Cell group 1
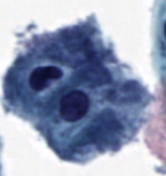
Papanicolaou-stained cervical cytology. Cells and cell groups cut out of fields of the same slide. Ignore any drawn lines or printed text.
Finding: shift in flora suggestive of bacterial vaginosis
Category: organism
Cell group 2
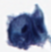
Finding: shift in flora suggestive of bacterial vaginosis
Category: organism
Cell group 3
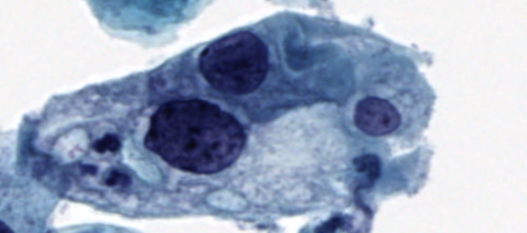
Finding: LSIL
Category: epithelial cell abnormality, squamous
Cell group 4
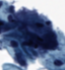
Finding: shift in flora suggestive of bacterial vaginosis
Category: organism
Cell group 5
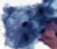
Finding: shift in flora suggestive of bacterial vaginosis
Category: organism
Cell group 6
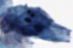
Finding: shift in flora suggestive of bacterial vaginosis
Category: organism